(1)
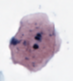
Papanicolaou-stained cervical cytology.
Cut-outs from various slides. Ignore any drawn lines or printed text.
This shows superficial squamous cell(s).
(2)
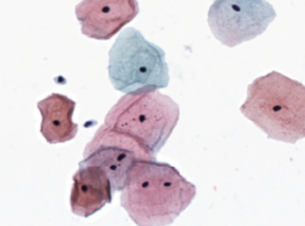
The finding here is superficial squamous cell(s).
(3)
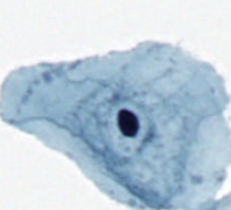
Read as superficial squamous cell(s).
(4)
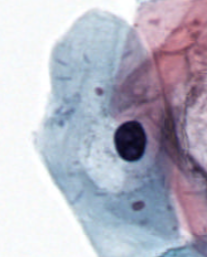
Seen here: ASC-US (category: epithelial cell abnormality, squamous).